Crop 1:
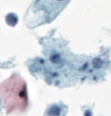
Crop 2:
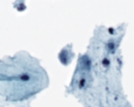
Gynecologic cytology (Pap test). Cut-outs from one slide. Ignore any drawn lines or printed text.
Crop 1: Trichomonas vaginalis
Crop 2: Trichomonas vaginalis